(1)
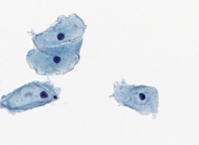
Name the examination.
Papanicolaou-stained cervical cytology.
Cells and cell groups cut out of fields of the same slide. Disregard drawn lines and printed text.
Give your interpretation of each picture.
This shows intermediate squamous cell(s).
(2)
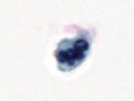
Polymorphonuclear neutrophil(s).
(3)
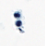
This shows polymorphonuclear neutrophil(s).